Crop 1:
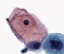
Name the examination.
Pap test, light microscopy.
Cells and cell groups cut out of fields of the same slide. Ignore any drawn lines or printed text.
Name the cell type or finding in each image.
Superficial squamous cell(s).
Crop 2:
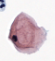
This shows superficial squamous cell(s).